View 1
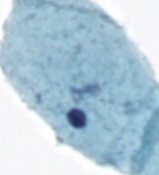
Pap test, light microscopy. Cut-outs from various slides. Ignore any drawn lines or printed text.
Interpretation: superficial squamous cell(s).
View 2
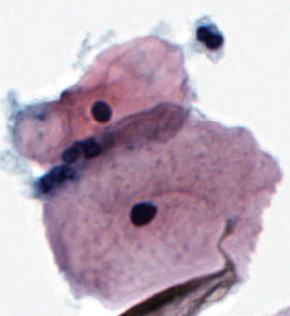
Superficial squamous cell(s). Category: normal cellular component.